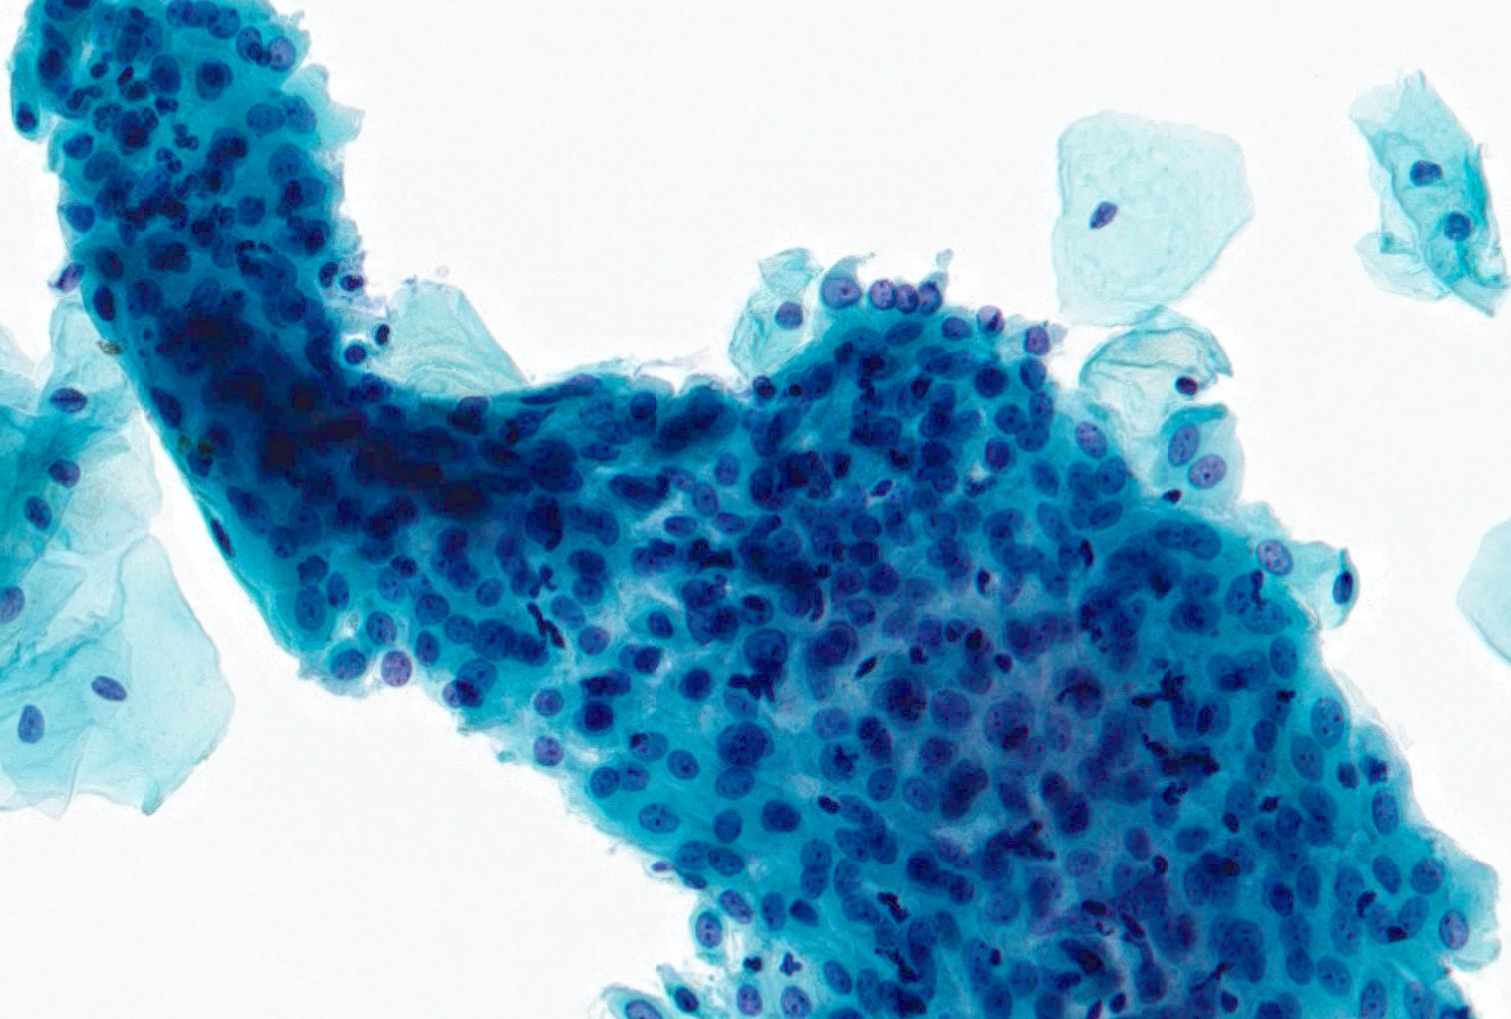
Gynecologic cytology (Pap test).
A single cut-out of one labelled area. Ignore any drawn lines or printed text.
{"finding": "squamous metaplasia", "category": "non-neoplastic finding"}